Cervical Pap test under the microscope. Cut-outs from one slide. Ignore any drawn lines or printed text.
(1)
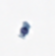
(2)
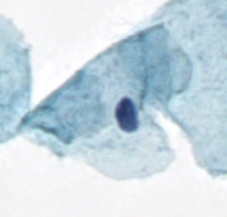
Image 1: endocervical glandular cell(s)
Image 2: intermediate squamous cell(s)